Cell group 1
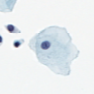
Pap test, light microscopy.
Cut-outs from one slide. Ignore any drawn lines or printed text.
Finding: intermediate squamous cell(s)
Category: normal cellular component
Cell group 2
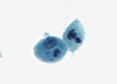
Finding: squamous metaplasia
Category: non-neoplastic finding
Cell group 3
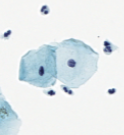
Finding: intermediate squamous cell(s)
Category: normal cellular component
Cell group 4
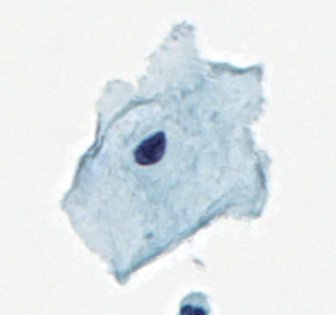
Finding: intermediate squamous cell(s)
Category: normal cellular component